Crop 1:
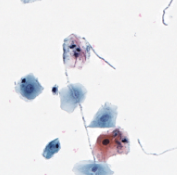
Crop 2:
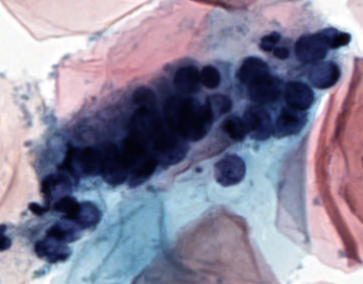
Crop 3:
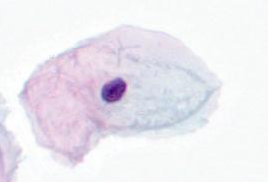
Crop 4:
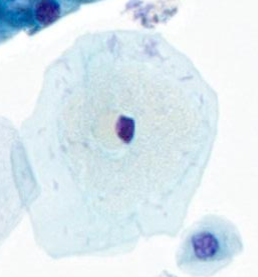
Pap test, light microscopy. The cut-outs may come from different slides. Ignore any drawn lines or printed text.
{"crop_1": "Candida spp.", "crop_2": "endocervical cell(s)", "crop_3": "superficial squamous cell(s)", "crop_4": "superficial squamous cell(s)"}